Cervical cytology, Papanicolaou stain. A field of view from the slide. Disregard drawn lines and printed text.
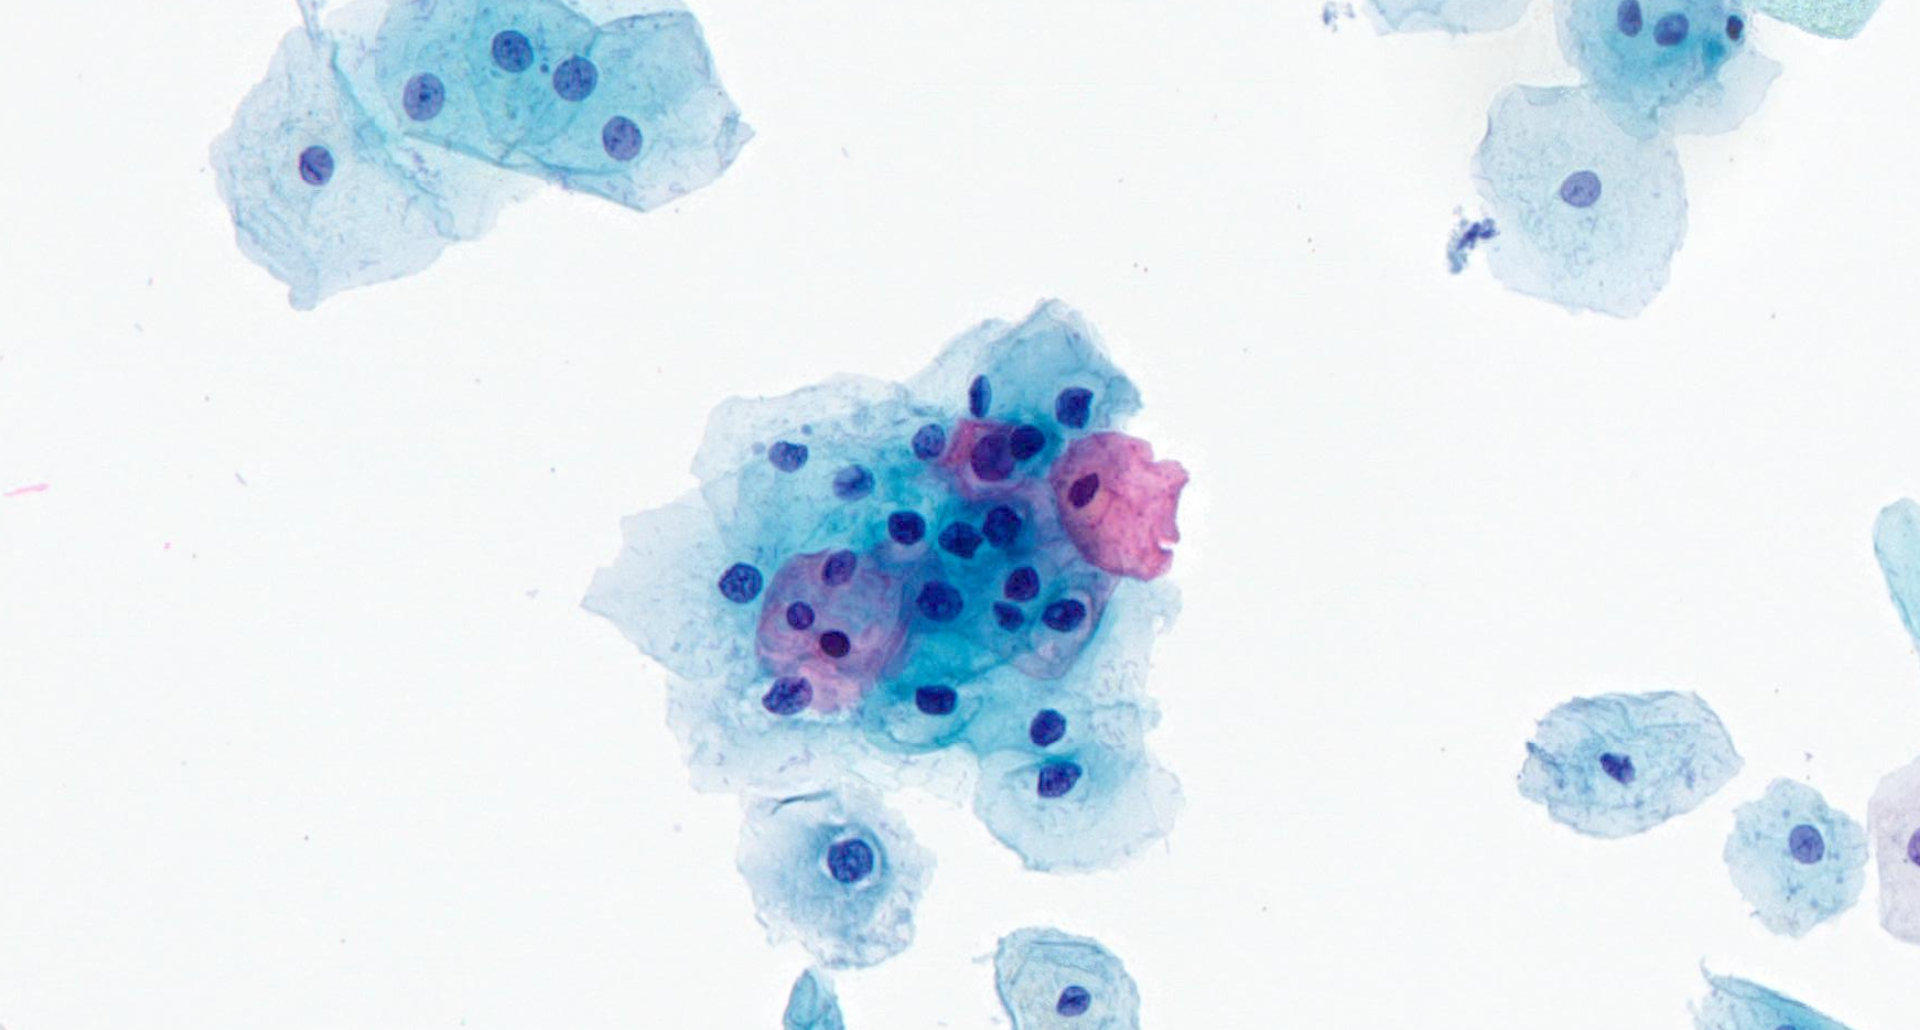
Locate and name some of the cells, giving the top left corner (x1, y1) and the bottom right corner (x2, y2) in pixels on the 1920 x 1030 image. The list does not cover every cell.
1. ASC-US: x1=550, y1=200, x2=1207, y2=988